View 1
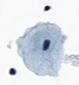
Cervical cytology, Papanicolaou stain.
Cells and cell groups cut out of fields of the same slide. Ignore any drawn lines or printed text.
The finding here is intermediate squamous cell(s).
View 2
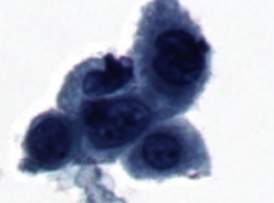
Interpretation: high-grade squamous intraepithelial lesion (HSIL).
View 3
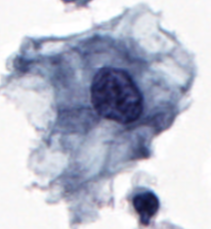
The finding here is low-grade squamous intraepithelial lesion (LSIL).
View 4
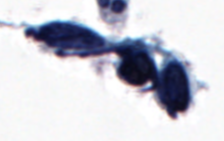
Seen here: high-grade squamous intraepithelial lesion (HSIL) (category: epithelial cell abnormality, squamous).
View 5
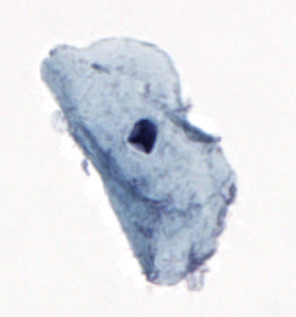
The finding here is intermediate squamous cell(s).